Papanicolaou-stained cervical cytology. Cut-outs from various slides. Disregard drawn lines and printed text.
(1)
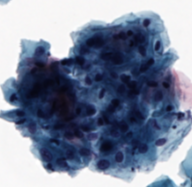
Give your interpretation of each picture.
Squamous metaplasia.
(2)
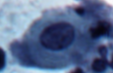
ASC-H. Category: epithelial cell abnormality, squamous.
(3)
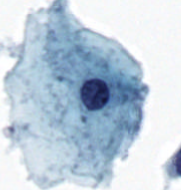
Seen here: intermediate squamous cell(s) (category: normal cellular component).
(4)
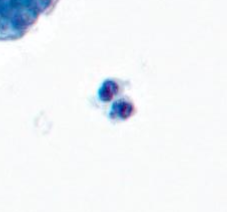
Polymorphonuclear neutrophil(s).
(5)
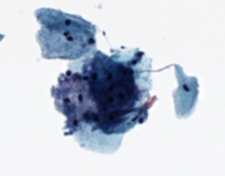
Seen here: fungal organisms morphologically consistent with Candida spp. (category: organism).
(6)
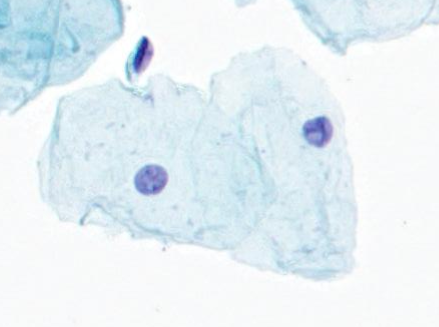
Interpretation: intermediate squamous cell(s).
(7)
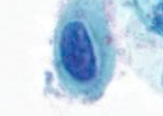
ASC-H.
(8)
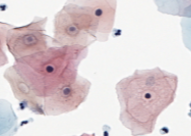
The finding here is superficial squamous cell(s).